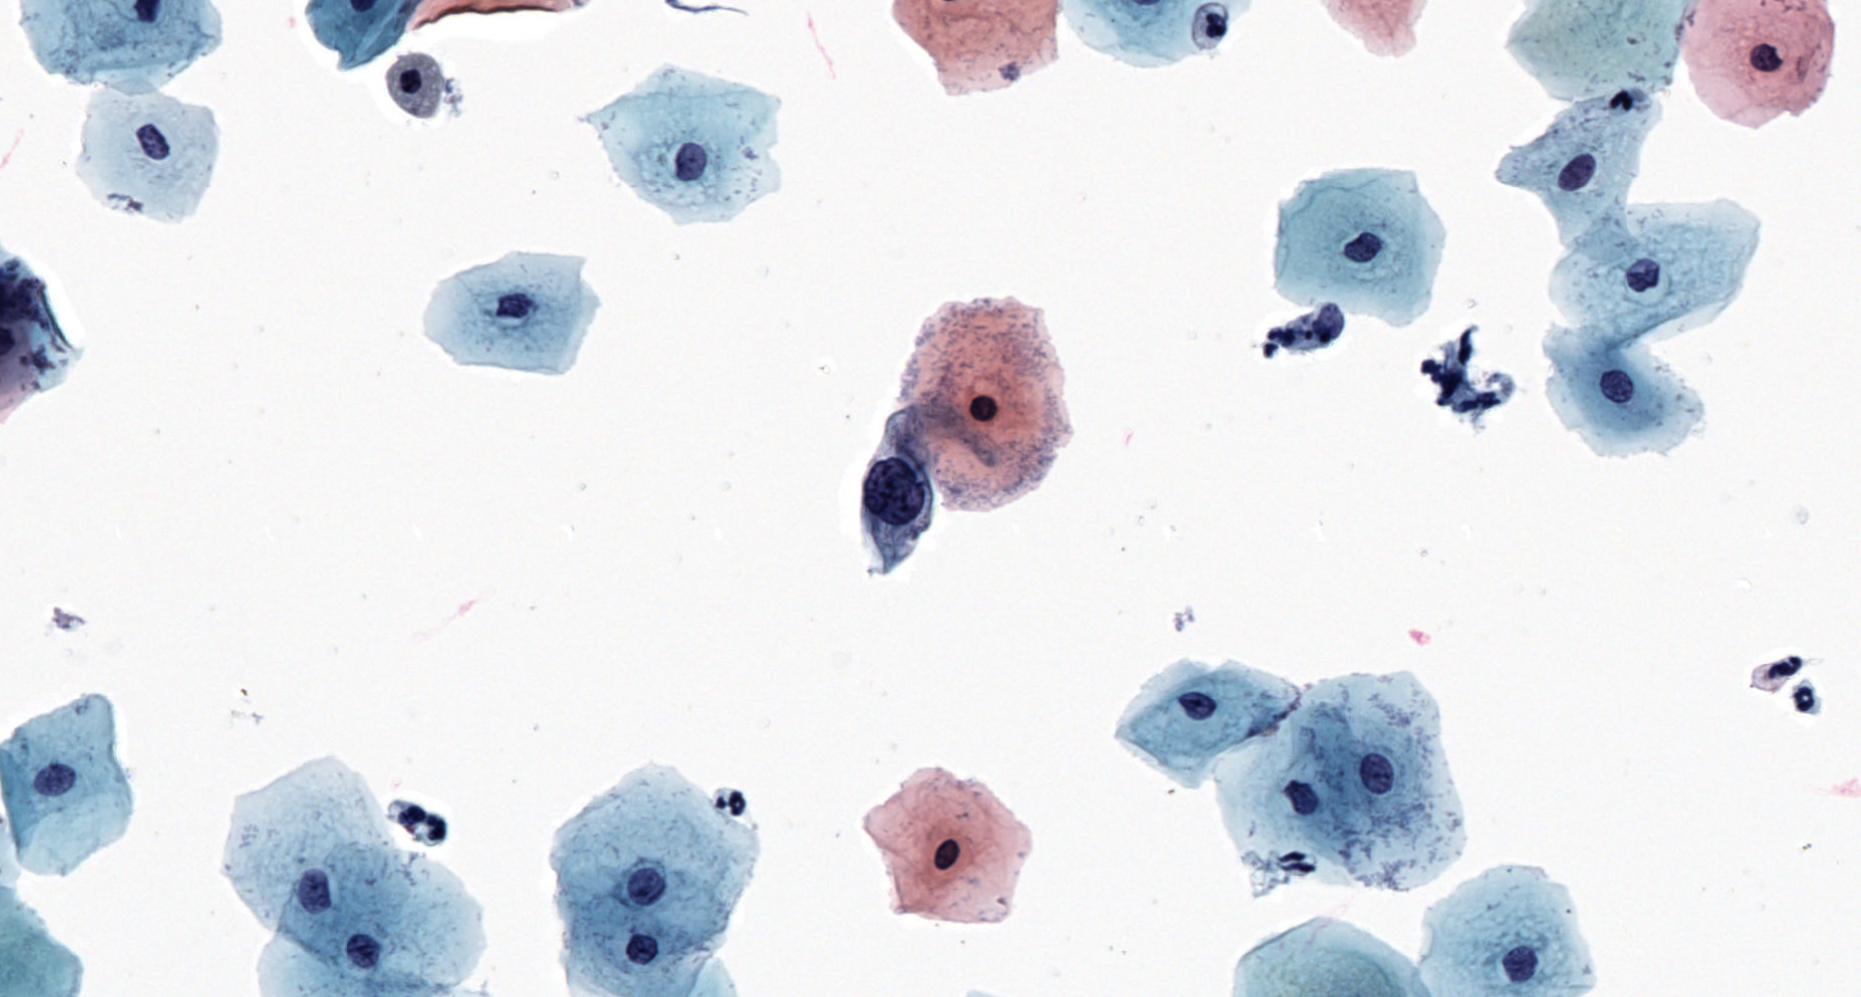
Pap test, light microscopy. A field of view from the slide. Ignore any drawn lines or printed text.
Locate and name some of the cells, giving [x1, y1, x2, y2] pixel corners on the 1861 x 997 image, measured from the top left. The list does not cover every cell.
High-grade squamous intraepithelial lesion (HSIL) at [807, 414, 975, 621]
High-grade squamous intraepithelial lesion (HSIL) at [832, 384, 999, 633]
Superficial squamous cell(s) at [835, 746, 1062, 961]
Superficial squamous cell(s) at [891, 268, 1078, 518]